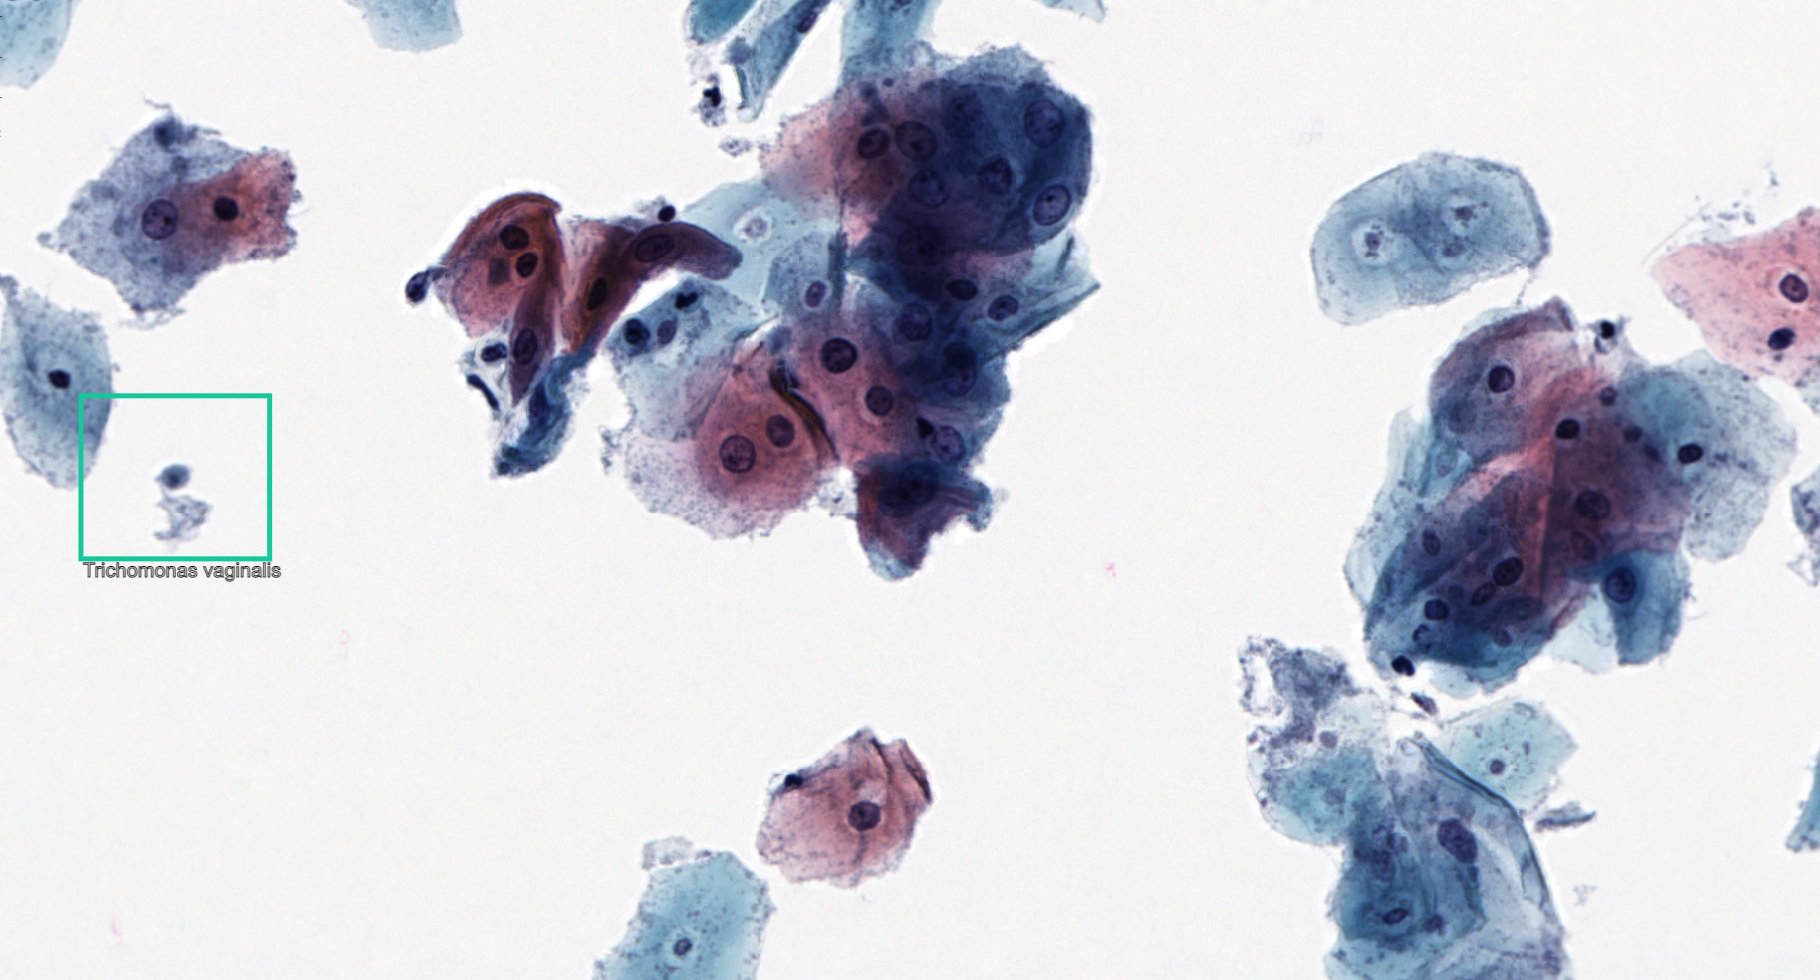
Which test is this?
Gynecologic cytology (Pap test).
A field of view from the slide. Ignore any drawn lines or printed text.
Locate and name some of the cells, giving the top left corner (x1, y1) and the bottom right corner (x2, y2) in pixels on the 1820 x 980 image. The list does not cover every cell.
- x1=81, y1=396, x2=270, y2=559: Trichomonas vaginalis
- x1=1241, y1=72, x2=1609, y2=395: squamous cell(s) with a perinuclear halo